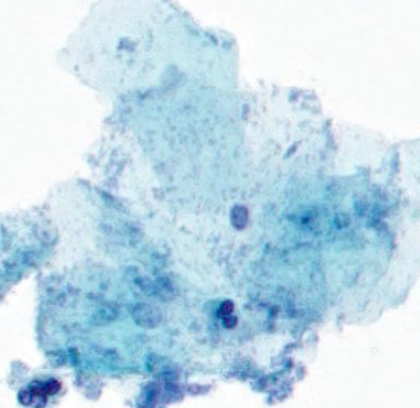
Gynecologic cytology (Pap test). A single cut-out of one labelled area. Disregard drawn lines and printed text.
Finding: shift in flora suggestive of bacterial vaginosis
Category: organism